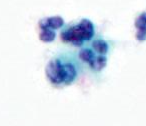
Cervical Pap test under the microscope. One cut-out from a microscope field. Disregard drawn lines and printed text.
Polymorphonuclear neutrophil(s).